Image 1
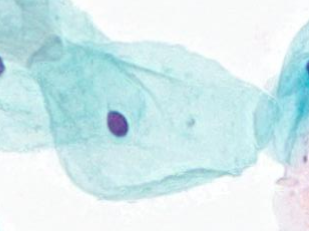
Papanicolaou-stained cervical cytology.
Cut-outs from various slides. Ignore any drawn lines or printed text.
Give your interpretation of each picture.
Seen here: intermediate squamous cell(s) (category: normal cellular component).
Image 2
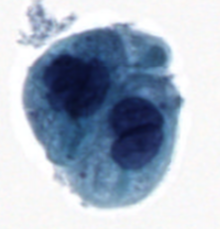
This shows ASC-H.